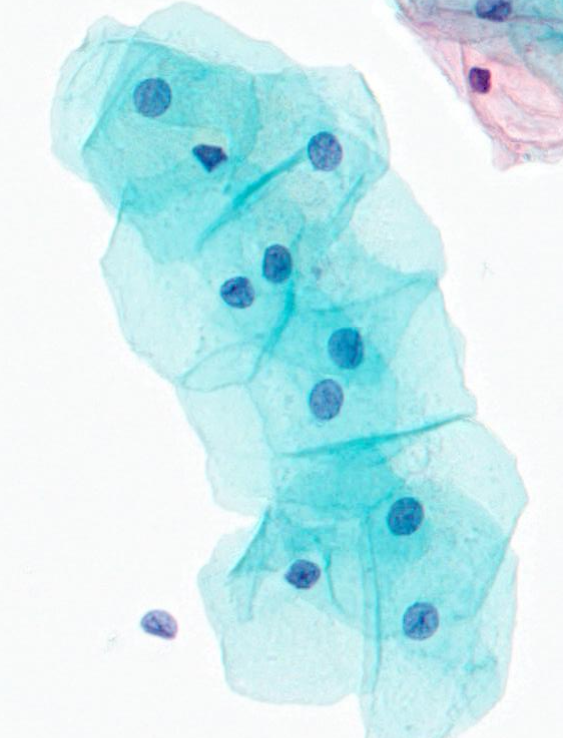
Pap test, light microscopy.
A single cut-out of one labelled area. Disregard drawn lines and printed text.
Intermediate squamous cell(s). Category: normal cellular component.